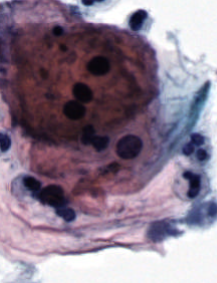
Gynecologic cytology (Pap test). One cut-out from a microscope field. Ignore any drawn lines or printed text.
Seen here: superficial squamous cell(s) (category: normal cellular component).